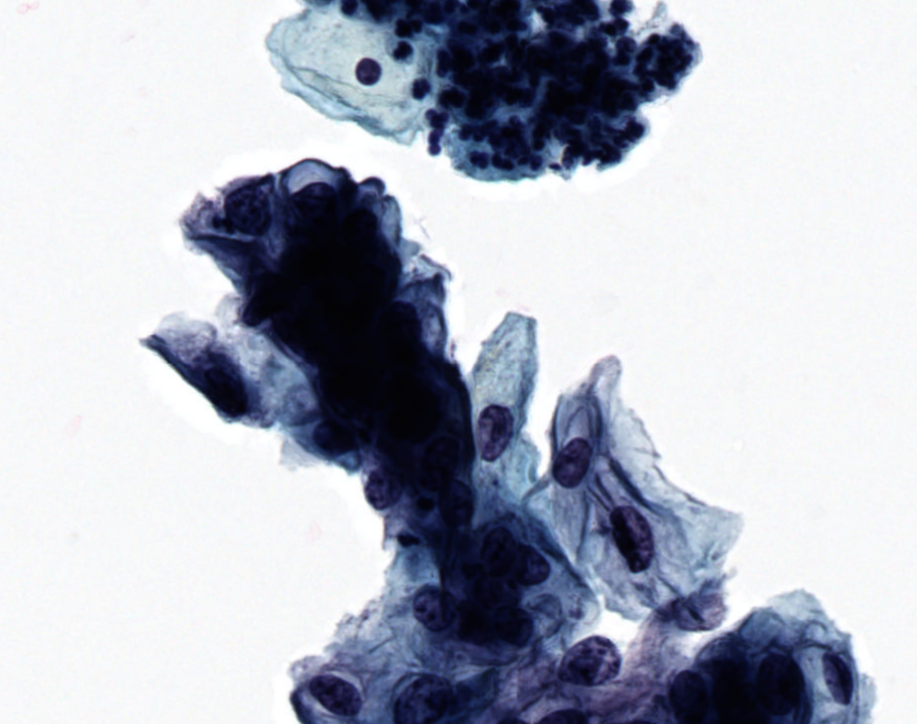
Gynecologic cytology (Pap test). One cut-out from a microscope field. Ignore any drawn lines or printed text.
Seen here: LSIL (category: epithelial cell abnormality, squamous).